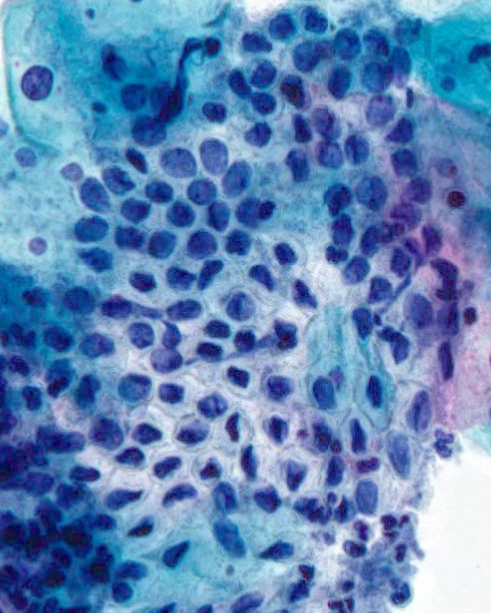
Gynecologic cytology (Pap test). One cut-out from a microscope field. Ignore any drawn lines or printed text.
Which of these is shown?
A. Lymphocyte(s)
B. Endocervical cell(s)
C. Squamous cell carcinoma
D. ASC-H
B. Endocervical cell(s)